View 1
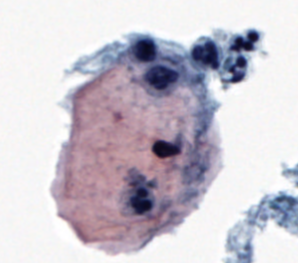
Pap test, light microscopy.
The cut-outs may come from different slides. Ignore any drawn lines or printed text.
Finding: superficial squamous cell(s)
Category: normal cellular component
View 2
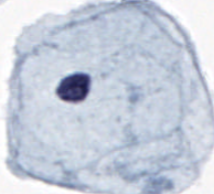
Finding: intermediate squamous cell(s)
Category: normal cellular component
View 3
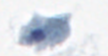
Finding: Trichomonas vaginalis
Category: organism
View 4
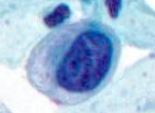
Finding: high-grade squamous intraepithelial lesion (HSIL)
Category: epithelial cell abnormality, squamous
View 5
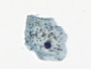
Finding: intermediate squamous cell(s)
Category: normal cellular component